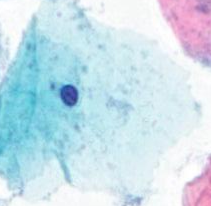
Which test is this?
Cervical Pap test under the microscope.
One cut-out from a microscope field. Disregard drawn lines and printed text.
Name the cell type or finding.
Superficial squamous cell(s).